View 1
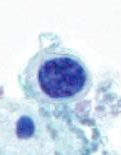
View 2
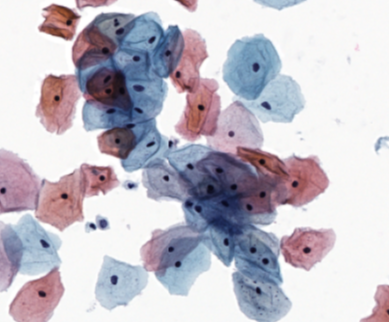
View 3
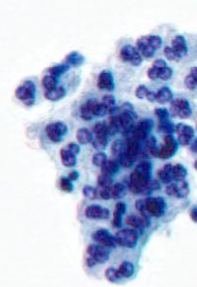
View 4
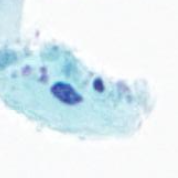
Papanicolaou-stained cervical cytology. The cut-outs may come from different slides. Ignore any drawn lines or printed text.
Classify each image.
View 1: HSIL
View 2: superficial squamous cell(s)
View 3: neutrophil(s)
View 4: superficial squamous cell(s)